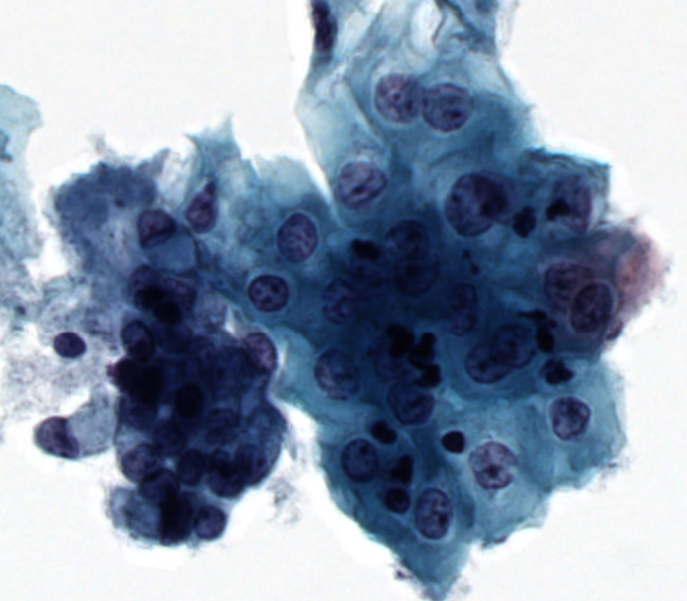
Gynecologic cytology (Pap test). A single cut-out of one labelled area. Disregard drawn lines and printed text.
ASC-US.